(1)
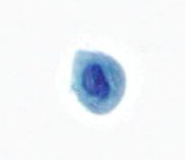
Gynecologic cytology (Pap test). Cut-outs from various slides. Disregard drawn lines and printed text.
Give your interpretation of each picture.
This shows atypical squamous cells of undetermined significance (ASC-US).
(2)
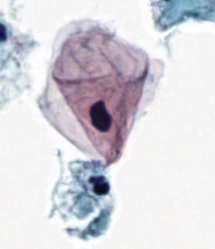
Interpretation: superficial squamous cell(s).
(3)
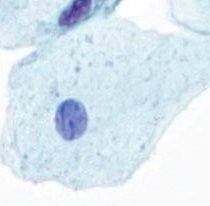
Intermediate squamous cell(s). Category: normal cellular component.
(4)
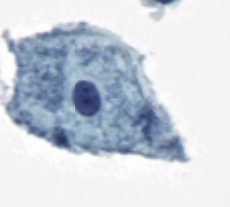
Seen here: intermediate squamous cell(s) (category: normal cellular component).
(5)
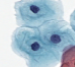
Seen here: intermediate squamous cell(s) (category: normal cellular component).
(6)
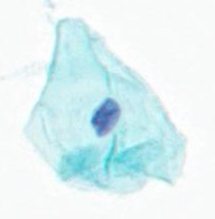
Seen here: intermediate squamous cell(s) (category: normal cellular component).